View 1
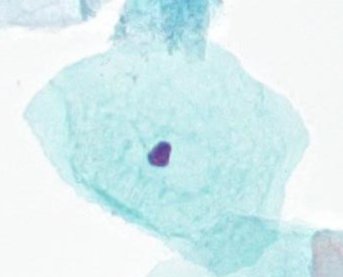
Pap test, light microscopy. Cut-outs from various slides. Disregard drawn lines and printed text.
Finding: superficial squamous cell(s)
Category: normal cellular component
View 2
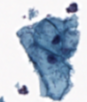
Finding: Gardnerella vaginalis
Category: organism
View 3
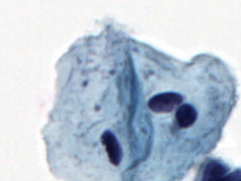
Finding: superficial squamous cell(s)
Category: normal cellular component
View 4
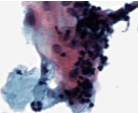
Finding: polymorphonuclear neutrophil(s)